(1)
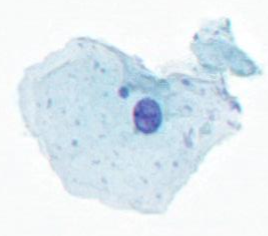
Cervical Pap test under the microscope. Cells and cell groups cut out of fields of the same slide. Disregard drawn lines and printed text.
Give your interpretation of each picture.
Intermediate squamous cell(s).
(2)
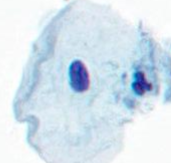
Interpretation: superficial squamous cell(s).
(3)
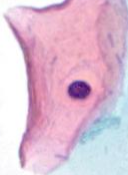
Interpretation: superficial squamous cell(s).
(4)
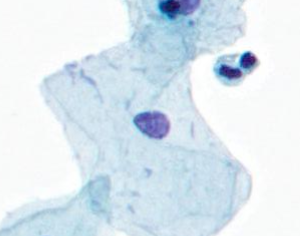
Interpretation: intermediate squamous cell(s).
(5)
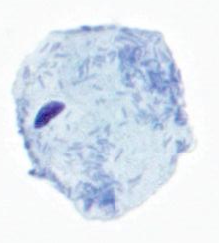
Superficial squamous cell(s). Category: normal cellular component.